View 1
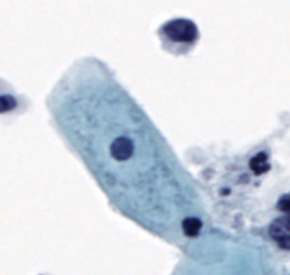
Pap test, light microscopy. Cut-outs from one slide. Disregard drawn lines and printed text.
Finding: superficial squamous cell(s)
Category: normal cellular component
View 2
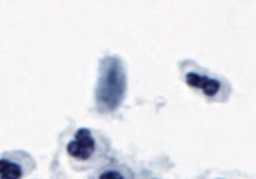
Finding: Trichomonas vaginalis
Category: organism
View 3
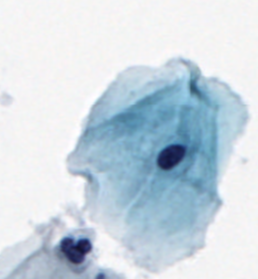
Finding: superficial squamous cell(s)
Category: normal cellular component
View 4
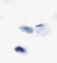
Finding: Trichomonas vaginalis
Category: organism
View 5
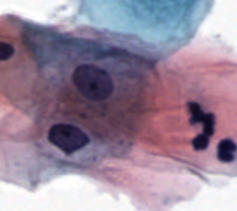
Finding: intermediate squamous cell(s)
Category: normal cellular component